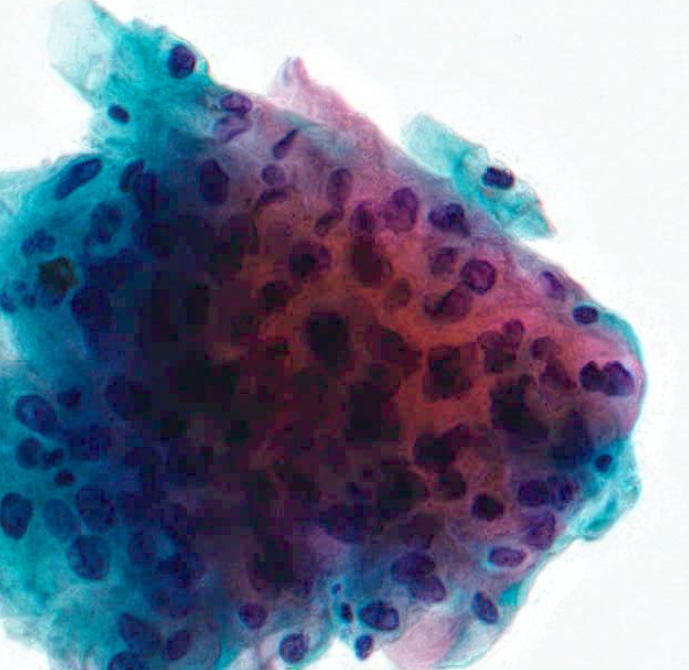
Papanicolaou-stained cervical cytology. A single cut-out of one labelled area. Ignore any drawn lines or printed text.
Seen here: atypical squamous cells of undetermined significance (ASC-US) (category: epithelial cell abnormality, squamous).